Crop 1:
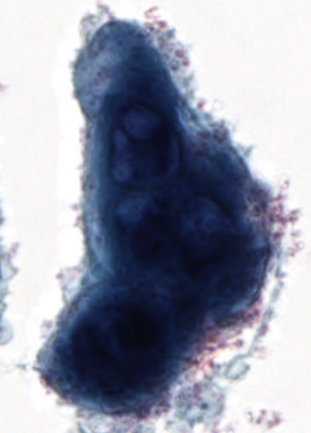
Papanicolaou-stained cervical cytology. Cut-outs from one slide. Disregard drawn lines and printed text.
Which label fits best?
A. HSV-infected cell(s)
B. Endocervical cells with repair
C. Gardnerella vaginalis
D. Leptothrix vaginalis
A. HSV-infected cell(s)
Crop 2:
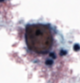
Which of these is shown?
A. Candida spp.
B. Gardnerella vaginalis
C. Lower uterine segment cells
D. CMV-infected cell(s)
B. Gardnerella vaginalis